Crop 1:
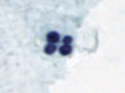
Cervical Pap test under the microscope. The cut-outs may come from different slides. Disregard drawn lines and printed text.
Finding: neutrophil(s)
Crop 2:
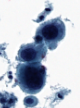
Finding: high-grade squamous intraepithelial lesion (HSIL)
Category: epithelial cell abnormality, squamous
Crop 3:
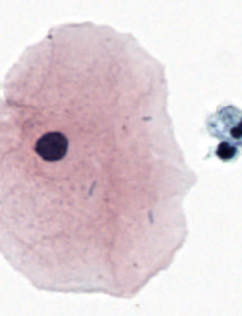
Finding: superficial squamous cell(s)
Category: normal cellular component
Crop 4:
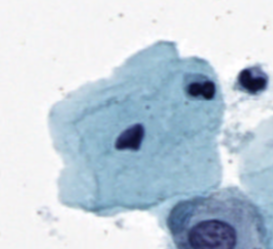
Finding: superficial squamous cell(s)
Category: normal cellular component
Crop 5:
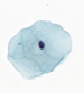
Finding: superficial squamous cell(s)
Category: normal cellular component
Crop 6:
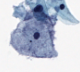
Finding: shift in flora suggestive of bacterial vaginosis
Category: organism
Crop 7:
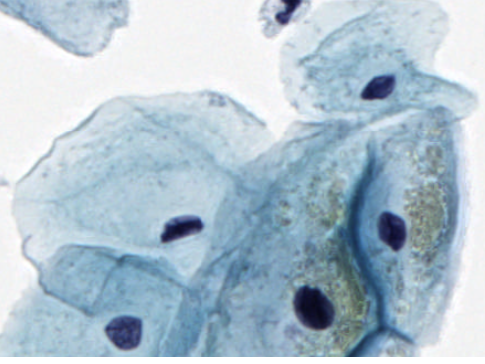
Finding: intermediate squamous cell(s)
Category: normal cellular component
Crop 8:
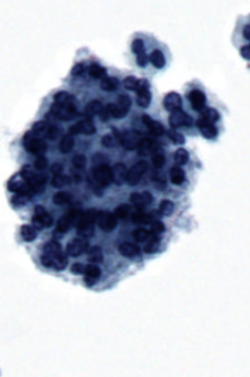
Finding: neutrophil(s)